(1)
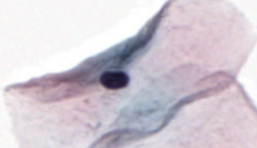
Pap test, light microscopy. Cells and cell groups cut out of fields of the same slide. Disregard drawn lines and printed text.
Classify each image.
Superficial squamous cell(s). Category: normal cellular component.
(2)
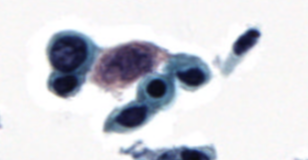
Seen here: HSIL (category: epithelial cell abnormality, squamous).
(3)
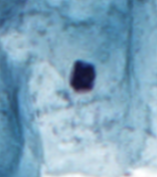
Read as superficial squamous cell(s).
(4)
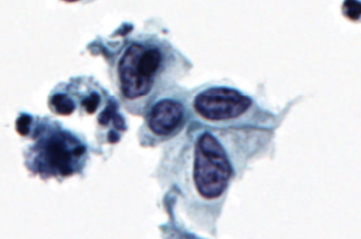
The finding here is HSIL.